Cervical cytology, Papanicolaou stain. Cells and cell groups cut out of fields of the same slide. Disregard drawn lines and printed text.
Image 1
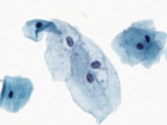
Intermediate squamous cell(s). Category: normal cellular component.
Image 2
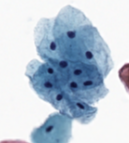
This shows intermediate squamous cell(s).
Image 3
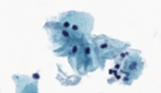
Intermediate squamous cell(s). Category: normal cellular component.
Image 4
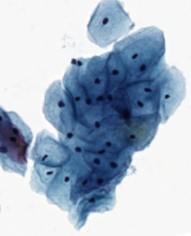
Seen here: superficial squamous cell(s) (category: normal cellular component).
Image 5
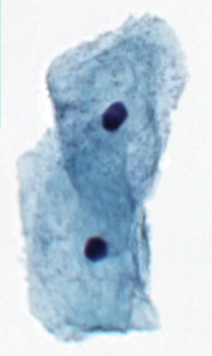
Superficial squamous cell(s). Category: normal cellular component.